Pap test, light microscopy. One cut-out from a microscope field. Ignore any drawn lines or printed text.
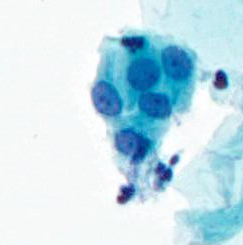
Read as ASC-H.